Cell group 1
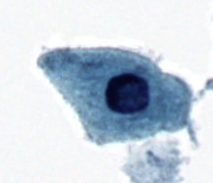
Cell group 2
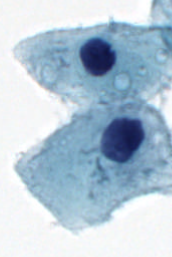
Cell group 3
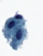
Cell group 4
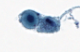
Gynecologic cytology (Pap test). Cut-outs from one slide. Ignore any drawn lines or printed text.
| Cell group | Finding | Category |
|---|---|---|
| 1 | ASC-US | epithelial cell abnormality, squamous |
| 2 | intermediate squamous cell(s) | normal cellular component |
| 3 | parabasal cell(s) | normal cellular component |
| 4 | parabasal cell(s) | normal cellular component |